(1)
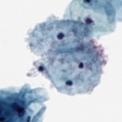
Cervical cytology, Papanicolaou stain.
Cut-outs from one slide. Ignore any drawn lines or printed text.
Gardnerella vaginalis. Category: organism.
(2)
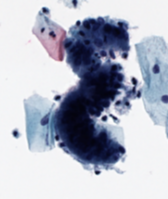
Read as endocervical glandular cell(s).
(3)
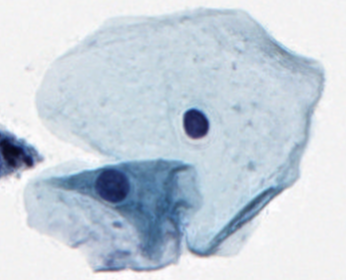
Read as intermediate squamous cell(s).
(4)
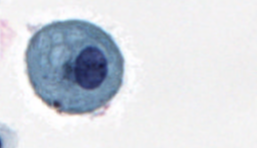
Interpretation: squamous metaplasia.
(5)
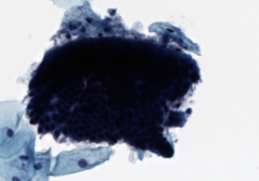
Endocervical glandular cell(s). Category: normal cellular component.
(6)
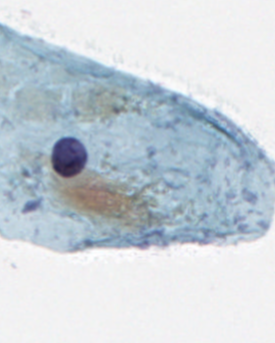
Intermediate squamous cell(s). Category: normal cellular component.